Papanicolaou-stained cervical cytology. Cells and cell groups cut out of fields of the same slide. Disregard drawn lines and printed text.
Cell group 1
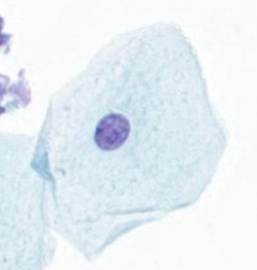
{"finding": "intermediate squamous cell(s)", "category": "normal cellular component"}
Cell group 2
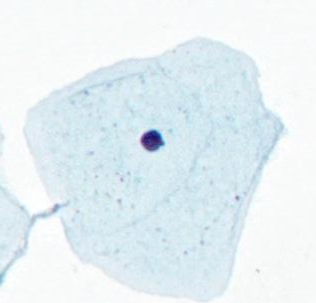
{"finding": "superficial squamous cell(s)", "category": "normal cellular component"}
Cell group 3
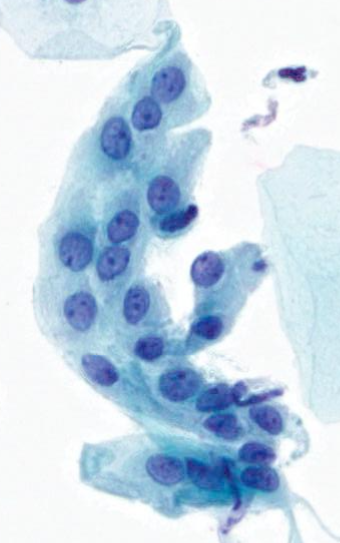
{"finding": "squamous metaplasia", "category": "non-neoplastic finding"}